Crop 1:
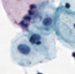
Pap test, light microscopy.
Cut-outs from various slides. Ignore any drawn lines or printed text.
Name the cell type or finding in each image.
The finding here is parabasal cell(s).
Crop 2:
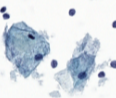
The finding here is Gardnerella vaginalis.
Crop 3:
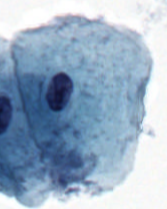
Intermediate squamous cell(s). Category: normal cellular component.
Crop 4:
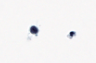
Read as polymorphonuclear neutrophil(s).